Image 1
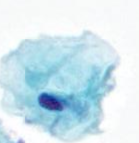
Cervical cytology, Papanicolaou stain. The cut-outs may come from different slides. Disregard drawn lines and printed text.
Finding: intermediate squamous cell(s)
Category: normal cellular component
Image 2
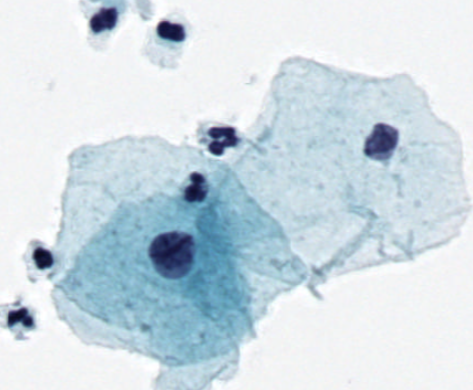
Finding: intermediate squamous cell(s)
Category: normal cellular component
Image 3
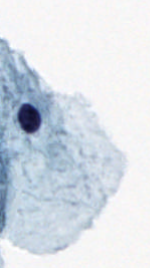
Finding: superficial squamous cell(s)
Category: normal cellular component
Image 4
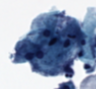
Finding: Gardnerella vaginalis (shift in flora suggestive of bacterial vaginosis)
Category: organism
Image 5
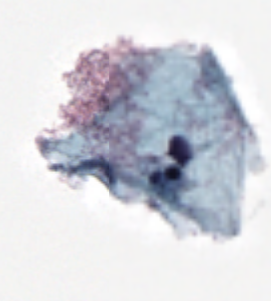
Finding: superficial squamous cell(s)
Category: normal cellular component